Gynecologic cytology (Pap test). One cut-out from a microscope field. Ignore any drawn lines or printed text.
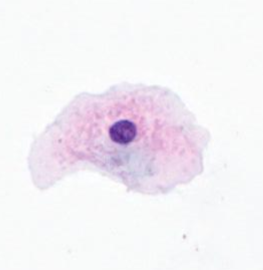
Keratotic change. Category: non-neoplastic finding.